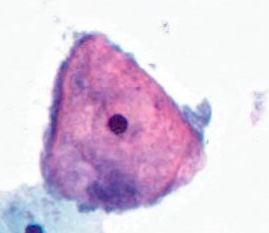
Papanicolaou-stained cervical cytology.
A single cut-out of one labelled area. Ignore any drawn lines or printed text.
The finding here is superficial squamous cell(s).